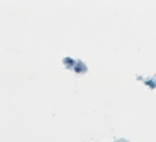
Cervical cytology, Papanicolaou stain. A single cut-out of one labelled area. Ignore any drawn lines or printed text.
This shows Trichomonas vaginalis.